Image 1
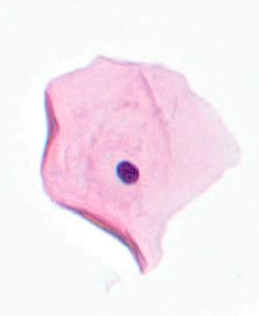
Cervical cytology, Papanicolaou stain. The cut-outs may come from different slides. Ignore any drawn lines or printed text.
{"finding": "superficial squamous cell(s)", "category": "normal cellular component"}
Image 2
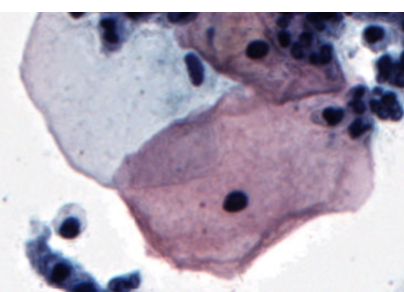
{"finding": "superficial squamous cell(s)", "category": "normal cellular component"}
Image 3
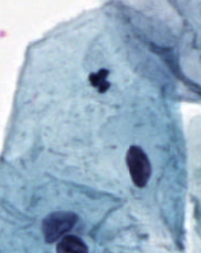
{"finding": "intermediate squamous cell(s)", "category": "normal cellular component"}
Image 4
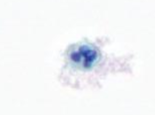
{"finding": "neutrophil(s)"}
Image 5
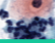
{"finding": "neutrophil(s)"}